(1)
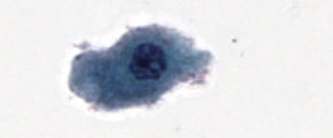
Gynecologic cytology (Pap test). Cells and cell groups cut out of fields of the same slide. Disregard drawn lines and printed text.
Seen here: atypical glandular cells, favor neoplastic (category: epithelial cell abnormality, glandular).
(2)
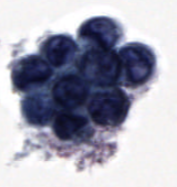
The finding here is adenocarcinoma, not otherwise specified.
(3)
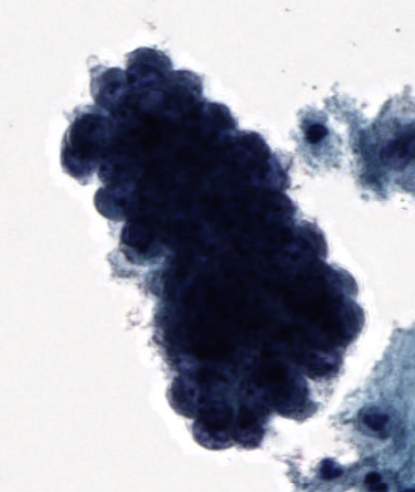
The finding here is endometrial adenocarcinoma.
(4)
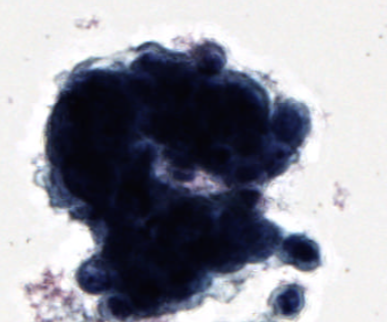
Interpretation: endometrial adenocarcinoma.
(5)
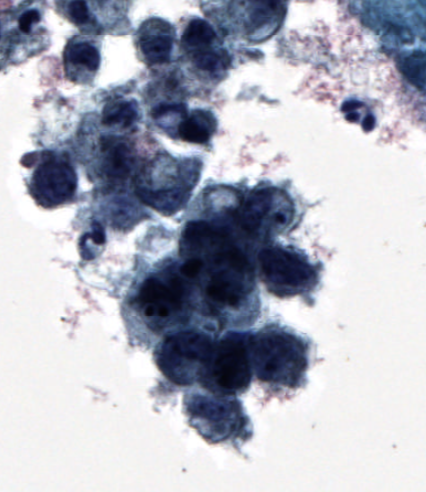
Adenocarcinoma, not otherwise specified.